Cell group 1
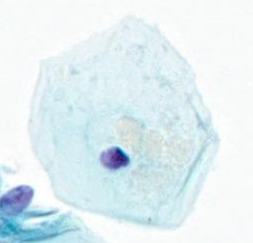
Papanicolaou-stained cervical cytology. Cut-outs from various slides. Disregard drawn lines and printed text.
Intermediate squamous cell(s). Category: normal cellular component.
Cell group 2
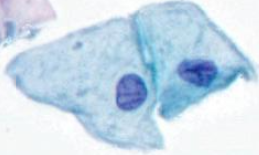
The finding here is intermediate squamous cell(s).
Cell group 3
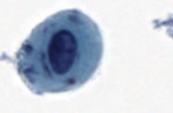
Parabasal cell(s).
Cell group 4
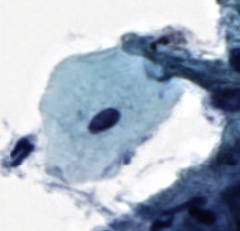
Intermediate squamous cell(s).
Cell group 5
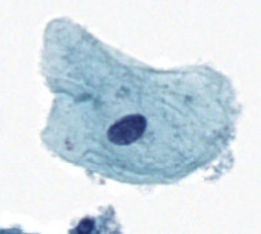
Intermediate squamous cell(s).